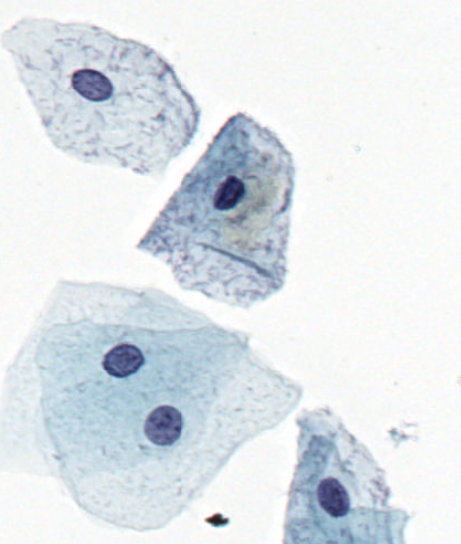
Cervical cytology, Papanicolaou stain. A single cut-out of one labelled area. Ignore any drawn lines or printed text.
The finding here is intermediate squamous cell(s).